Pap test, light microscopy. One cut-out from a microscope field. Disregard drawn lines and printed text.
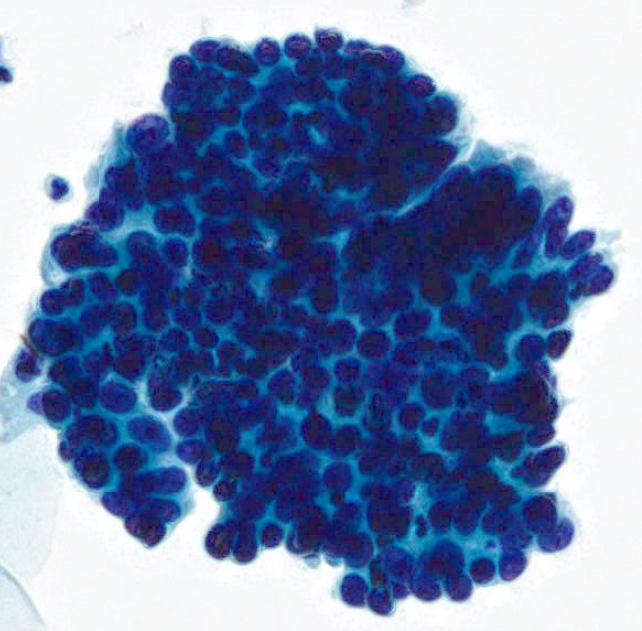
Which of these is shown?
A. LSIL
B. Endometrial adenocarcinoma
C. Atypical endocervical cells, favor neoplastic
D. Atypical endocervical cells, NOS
C. Atypical endocervical cells, favor neoplastic